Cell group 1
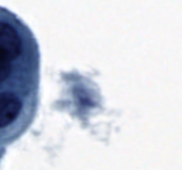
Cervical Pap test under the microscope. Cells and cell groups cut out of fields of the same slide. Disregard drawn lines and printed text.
Seen here: Trichomonas vaginalis (category: organism).
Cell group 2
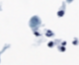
Seen here: Trichomonas vaginalis (category: organism).
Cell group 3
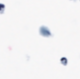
Trichomonas vaginalis.
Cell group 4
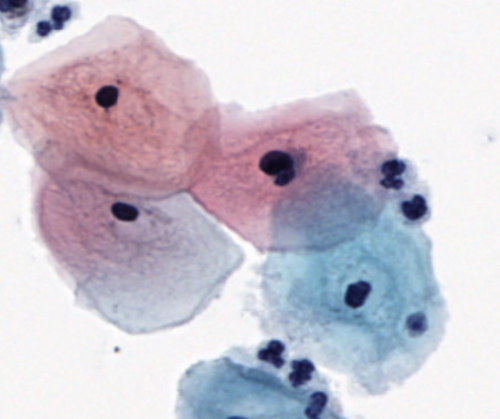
This shows superficial squamous cell(s).
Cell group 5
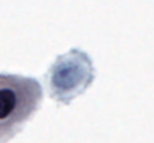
Read as Trichomonas vaginalis.
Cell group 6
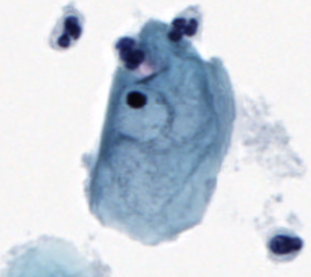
Superficial squamous cell(s). Category: normal cellular component.